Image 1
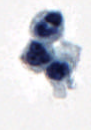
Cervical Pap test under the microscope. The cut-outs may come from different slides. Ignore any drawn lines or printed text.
Read as polymorphonuclear neutrophil(s).
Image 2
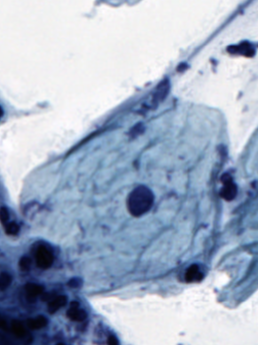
Superficial squamous cell(s). Category: normal cellular component.
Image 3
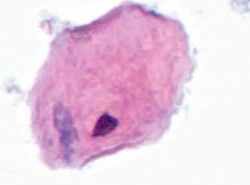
Interpretation: superficial squamous cell(s).
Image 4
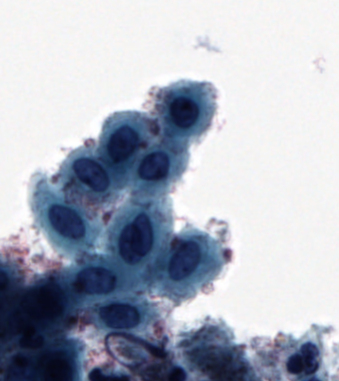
Seen here: parabasal cell(s) (category: normal cellular component).
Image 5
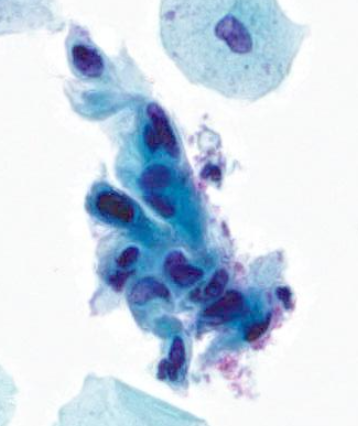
Interpretation: HSIL.